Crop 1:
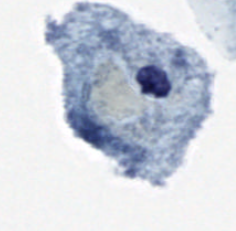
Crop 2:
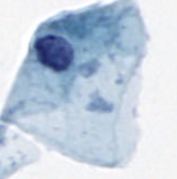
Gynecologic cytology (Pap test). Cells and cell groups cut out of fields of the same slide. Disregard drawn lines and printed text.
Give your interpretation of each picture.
Crop 1: Gardnerella vaginalis (shift in flora suggestive of bacterial vaginosis)
Crop 2: intermediate squamous cell(s)